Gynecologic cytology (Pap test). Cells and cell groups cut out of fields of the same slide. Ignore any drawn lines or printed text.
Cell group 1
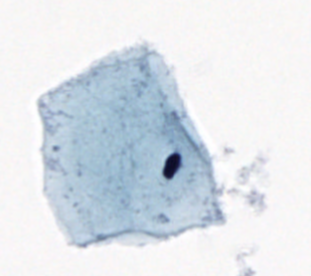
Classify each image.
This shows superficial squamous cell(s).
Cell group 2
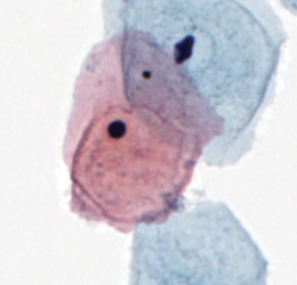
Interpretation: superficial squamous cell(s).
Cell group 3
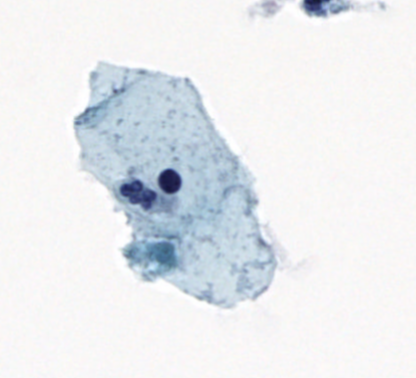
This shows superficial squamous cell(s).